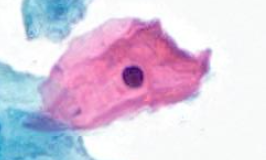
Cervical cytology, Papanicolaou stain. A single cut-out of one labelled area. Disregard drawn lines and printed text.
This shows superficial squamous cell(s).